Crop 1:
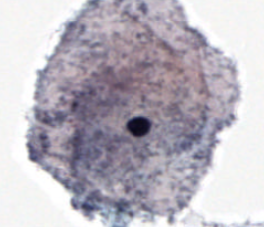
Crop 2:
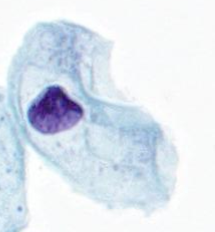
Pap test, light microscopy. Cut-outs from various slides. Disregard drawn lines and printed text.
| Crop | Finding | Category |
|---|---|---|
| 1 | Gardnerella vaginalis (shift in flora suggestive of bacterial vaginosis) | organism |
| 2 | low-grade squamous intraepithelial lesion (LSIL) | epithelial cell abnormality, squamous |